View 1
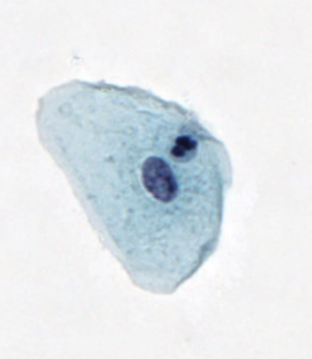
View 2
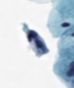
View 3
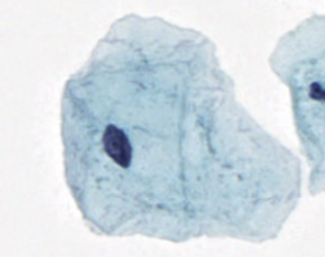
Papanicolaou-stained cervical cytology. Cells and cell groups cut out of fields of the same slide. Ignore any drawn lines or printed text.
View 1: intermediate squamous cell(s)
View 2: endocervical glandular cell(s)
View 3: intermediate squamous cell(s)